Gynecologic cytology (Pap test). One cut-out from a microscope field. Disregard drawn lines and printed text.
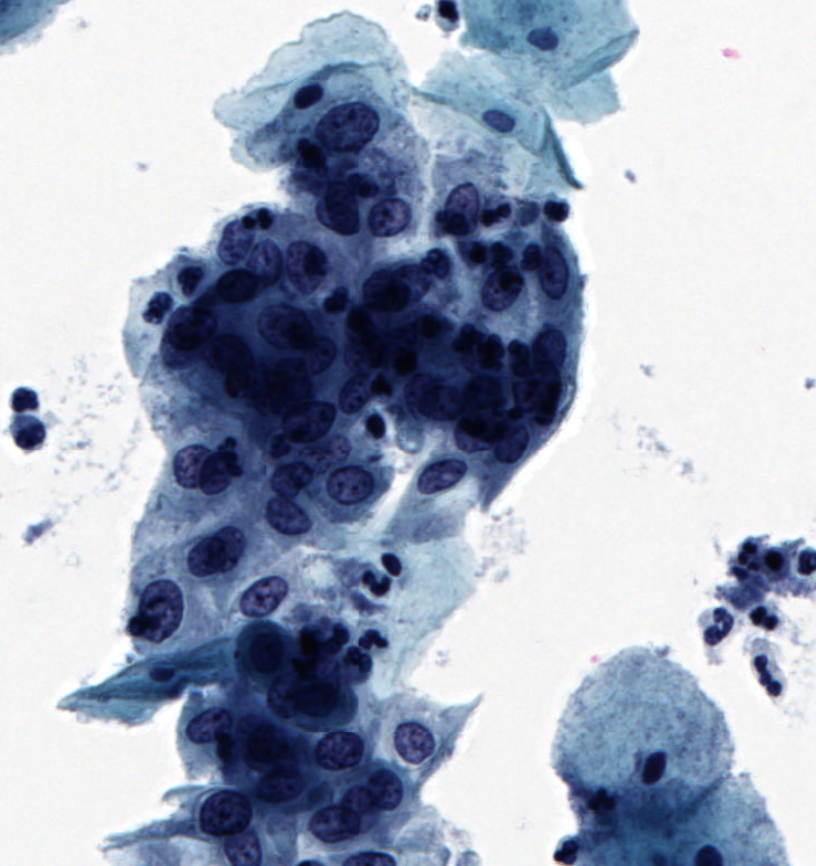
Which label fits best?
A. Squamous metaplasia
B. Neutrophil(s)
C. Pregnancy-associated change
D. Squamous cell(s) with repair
D. Squamous cell(s) with repair